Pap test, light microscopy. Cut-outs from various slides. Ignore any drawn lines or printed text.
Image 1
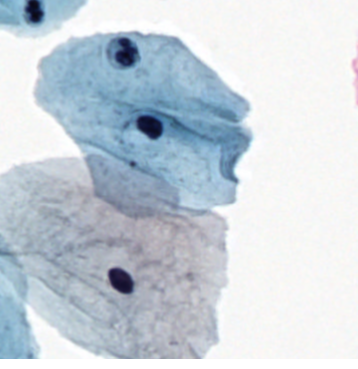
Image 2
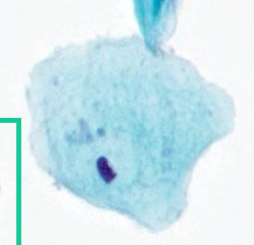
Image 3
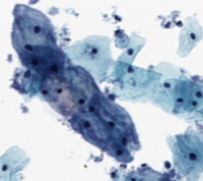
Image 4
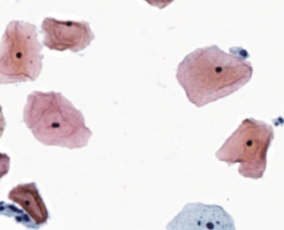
Image 1: superficial squamous cell(s)
Image 2: superficial squamous cell(s)
Image 3: Gardnerella vaginalis
Image 4: superficial squamous cell(s)